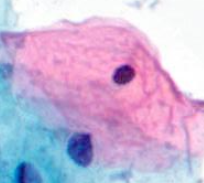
Cervical cytology, Papanicolaou stain.
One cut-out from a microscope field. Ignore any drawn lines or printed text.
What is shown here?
Superficial squamous cell(s).